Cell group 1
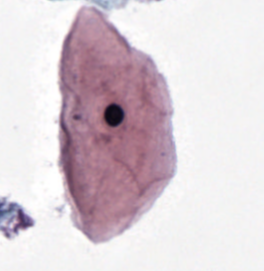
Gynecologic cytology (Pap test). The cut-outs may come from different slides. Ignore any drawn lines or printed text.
This shows superficial squamous cell(s).
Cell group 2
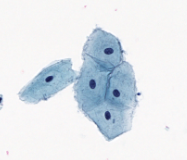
Interpretation: intermediate squamous cell(s).